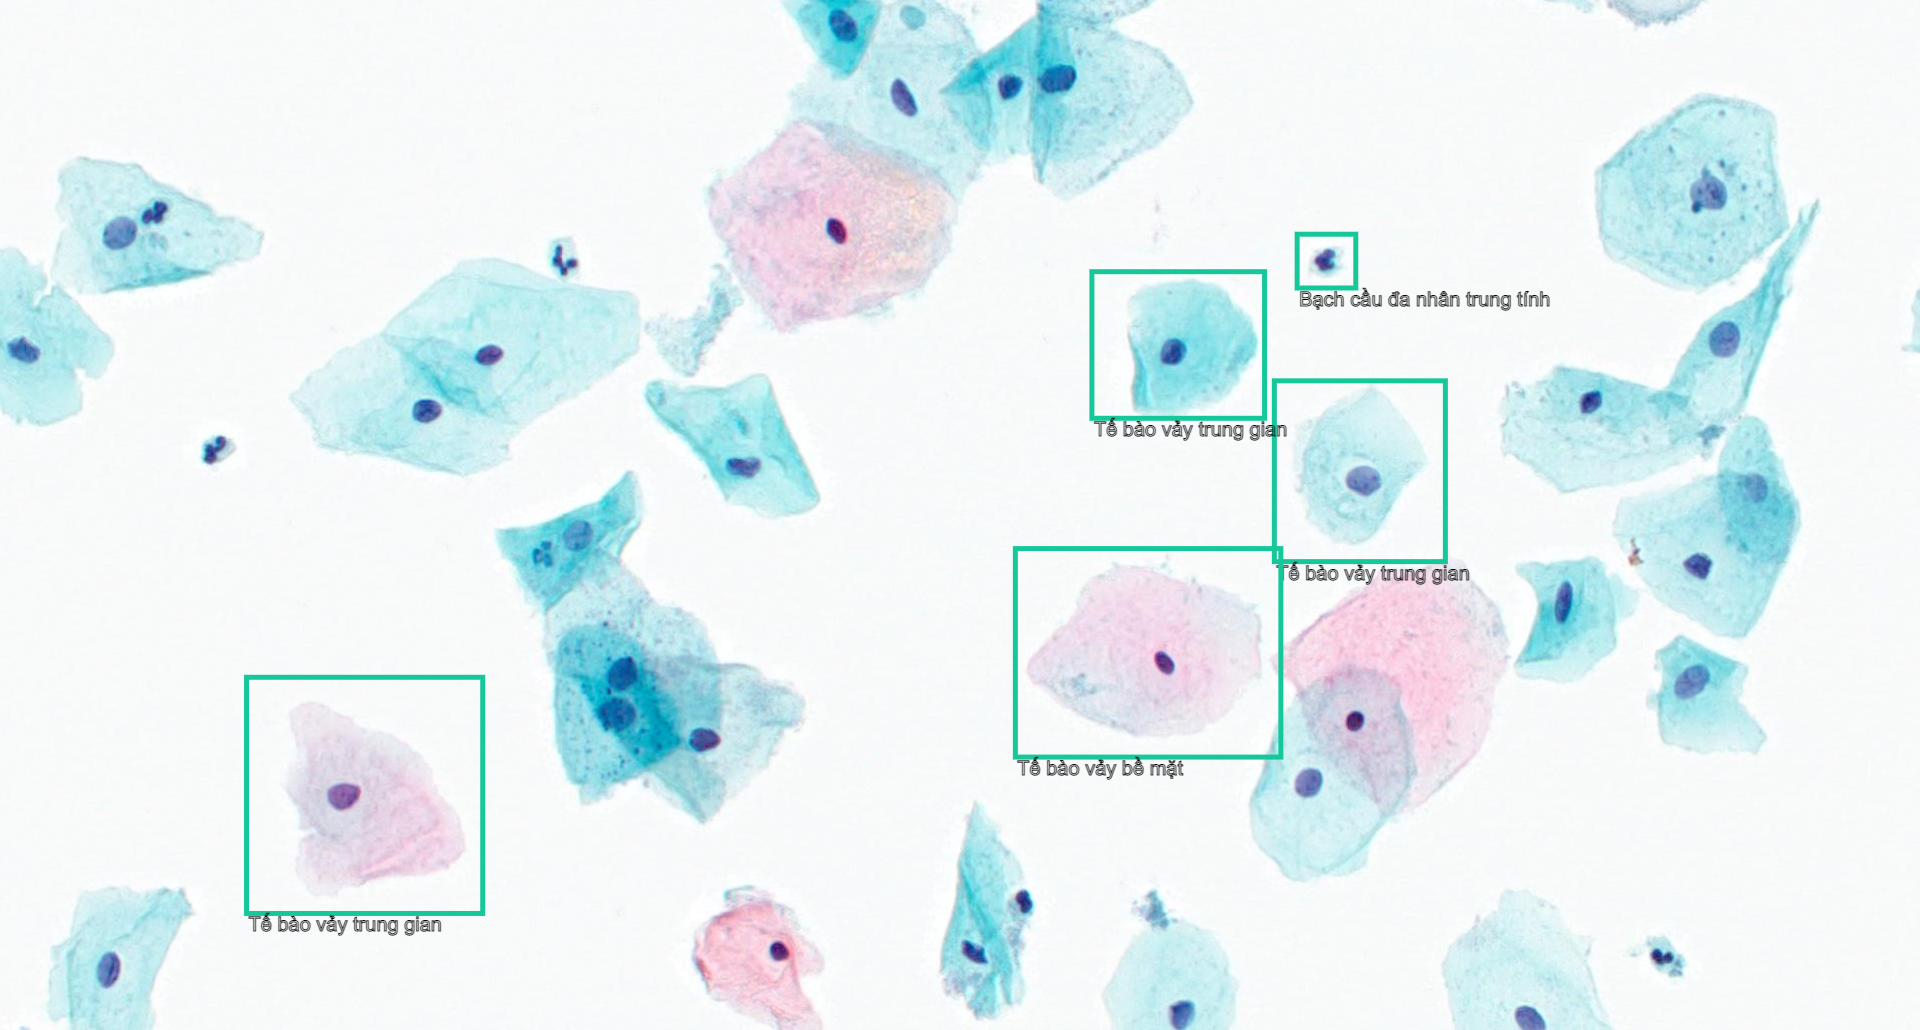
Papanicolaou-stained cervical cytology.
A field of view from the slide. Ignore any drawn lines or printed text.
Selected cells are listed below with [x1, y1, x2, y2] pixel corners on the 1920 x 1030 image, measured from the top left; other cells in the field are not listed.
1. Intermediate squamous cell(s): [247, 677, 483, 913]
2. Superficial squamous cell(s): [1015, 549, 1281, 757]
3. Intermediate squamous cell(s): [1092, 272, 1265, 418]
4. Intermediate squamous cell(s): [1274, 381, 1445, 562]
5. Neutrophil(s): [1297, 234, 1356, 288]
6. Intermediate squamous cell(s): [1571, 81, 1812, 303]